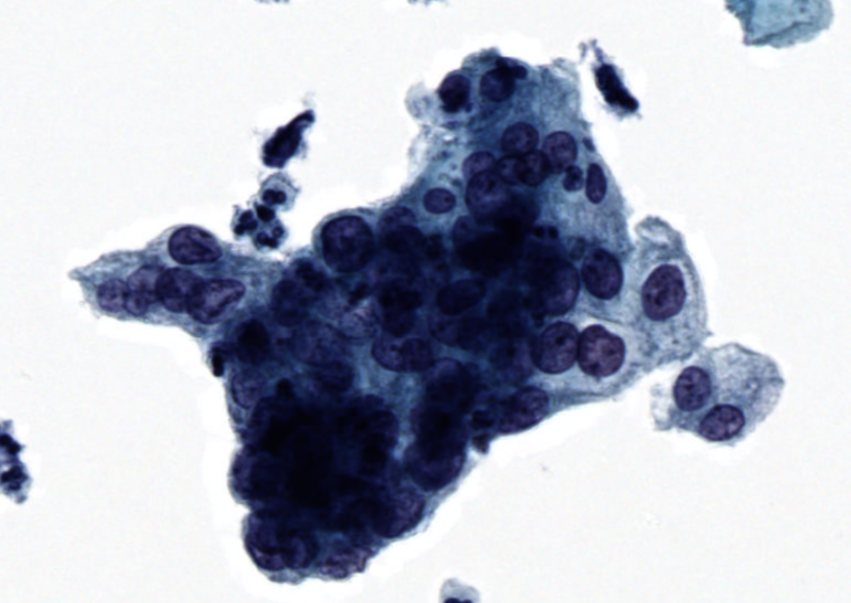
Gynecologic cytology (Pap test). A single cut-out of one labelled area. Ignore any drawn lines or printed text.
Seen here: HSIL (category: epithelial cell abnormality, squamous).